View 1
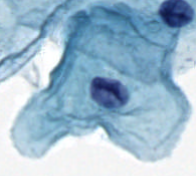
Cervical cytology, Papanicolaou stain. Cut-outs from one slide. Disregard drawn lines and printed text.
Seen here: intermediate squamous cell(s) (category: normal cellular component).
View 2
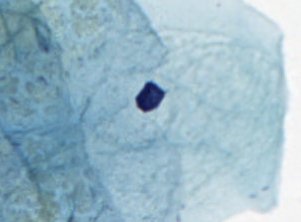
This shows superficial squamous cell(s).
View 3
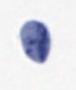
The finding here is lymphocyte(s).
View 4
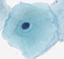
Squamous cell(s) with repair. Category: non-neoplastic finding.
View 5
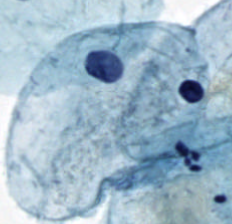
Read as intermediate squamous cell(s).
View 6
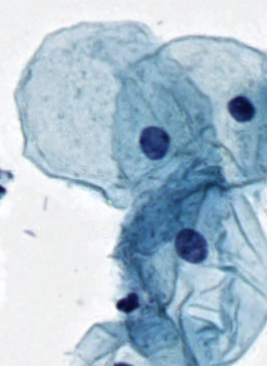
Interpretation: intermediate squamous cell(s).